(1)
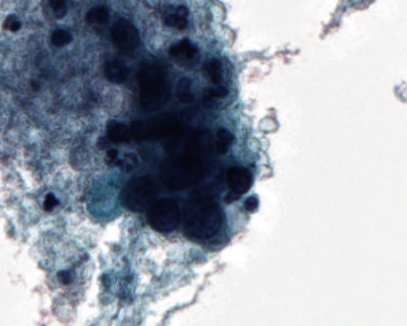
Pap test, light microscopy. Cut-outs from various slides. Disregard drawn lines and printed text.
Atypical glandular cells, not otherwise specified (AGC-NOS).
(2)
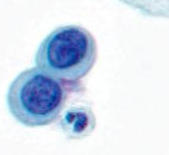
Interpretation: HSIL.
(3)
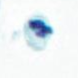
This shows neutrophil(s).
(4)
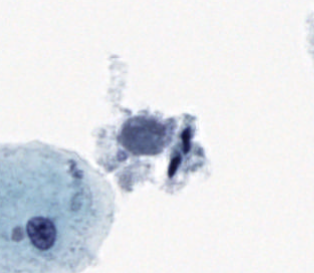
The finding here is Trichomonas vaginalis.
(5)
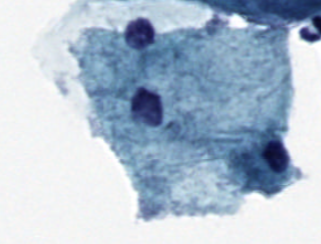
The finding here is intermediate squamous cell(s).
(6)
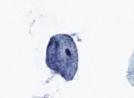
Seen here: Gardnerella vaginalis (shift in flora suggestive of bacterial vaginosis) (category: organism).
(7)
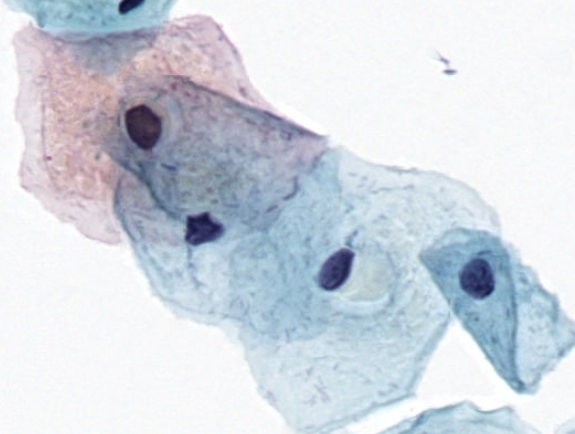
The finding here is intermediate squamous cell(s).
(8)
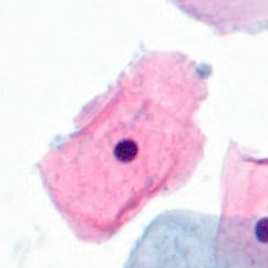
The finding here is superficial squamous cell(s).